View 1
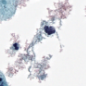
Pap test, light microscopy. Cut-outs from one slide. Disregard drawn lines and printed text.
Finding: Candida spp.
Category: organism
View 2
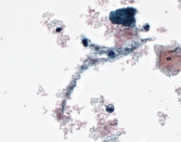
Finding: Candida spp.
Category: organism
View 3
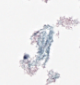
Finding: Candida spp.
Category: organism
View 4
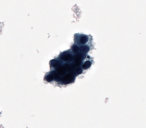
Finding: atypical glandular cells, not otherwise specified (AGC-NOS)
Category: epithelial cell abnormality, glandular